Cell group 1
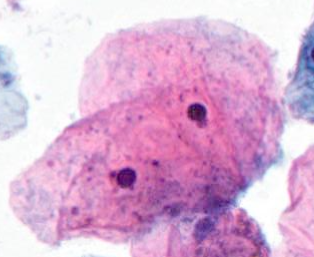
Cervical Pap test under the microscope.
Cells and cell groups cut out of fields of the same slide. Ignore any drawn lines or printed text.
Finding: superficial squamous cell(s)
Category: normal cellular component
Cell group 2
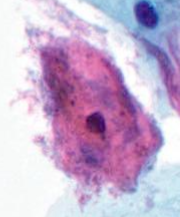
Finding: Gardnerella vaginalis
Category: organism
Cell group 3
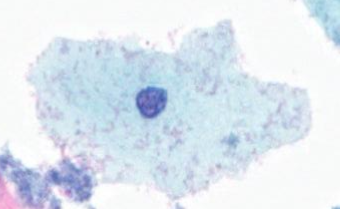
Finding: superficial squamous cell(s)
Category: normal cellular component
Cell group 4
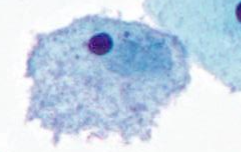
Finding: Gardnerella vaginalis
Category: organism